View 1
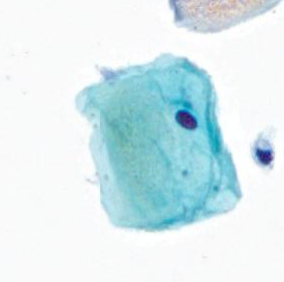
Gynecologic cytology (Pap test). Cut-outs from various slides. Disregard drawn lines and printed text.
Finding: superficial squamous cell(s)
Category: normal cellular component
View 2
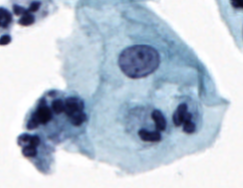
Finding: intermediate squamous cell(s)
Category: normal cellular component